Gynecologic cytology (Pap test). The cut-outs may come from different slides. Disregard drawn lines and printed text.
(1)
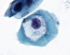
This shows low-grade squamous intraepithelial lesion (LSIL).
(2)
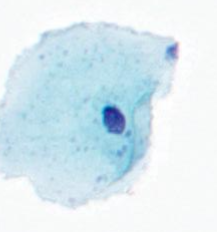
Intermediate squamous cell(s). Category: normal cellular component.